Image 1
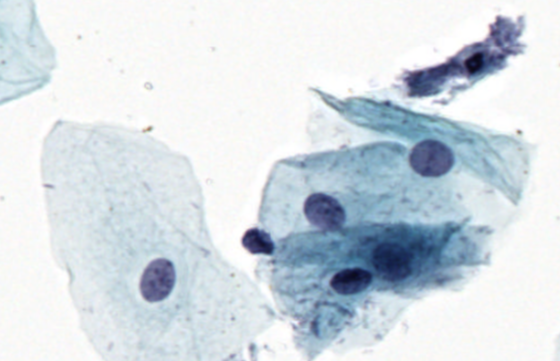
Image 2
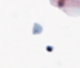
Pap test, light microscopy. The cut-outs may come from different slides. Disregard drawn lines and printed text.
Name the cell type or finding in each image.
Image 1: intermediate squamous cell(s)
Image 2: Trichomonas vaginalis